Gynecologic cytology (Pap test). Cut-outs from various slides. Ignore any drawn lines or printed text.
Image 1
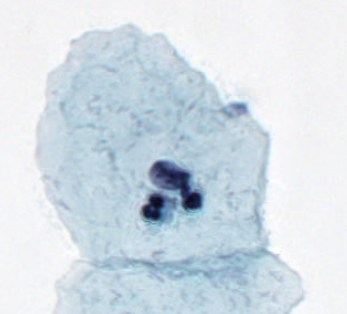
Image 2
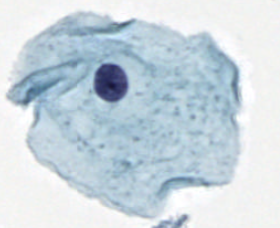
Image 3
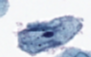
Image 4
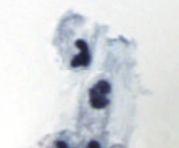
Image 1: intermediate squamous cell(s)
Image 2: intermediate squamous cell(s)
Image 3: Gardnerella vaginalis (shift in flora suggestive of bacterial vaginosis)
Image 4: neutrophil(s)